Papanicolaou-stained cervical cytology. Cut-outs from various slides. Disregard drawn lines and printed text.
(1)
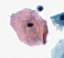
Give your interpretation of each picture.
Superficial squamous cell(s).
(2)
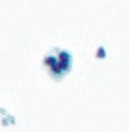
This shows polymorphonuclear neutrophil(s).
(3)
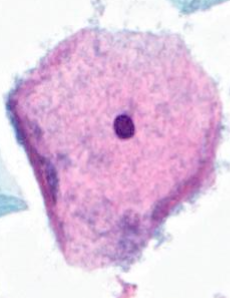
Interpretation: Gardnerella vaginalis (shift in flora suggestive of bacterial vaginosis).
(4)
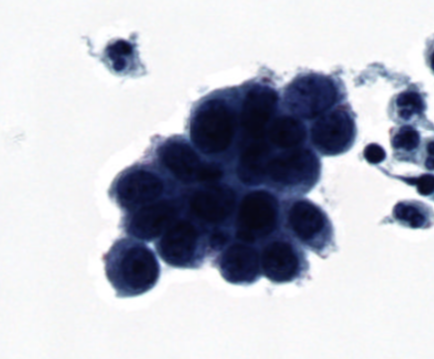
This shows HSIL.
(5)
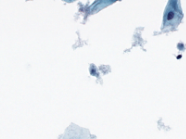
Trichomonas vaginalis. Category: organism.
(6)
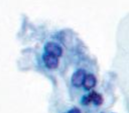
Interpretation: polymorphonuclear neutrophil(s).